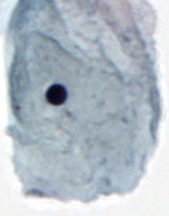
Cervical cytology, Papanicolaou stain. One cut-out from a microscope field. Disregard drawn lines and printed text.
Read as neutrophil(s).